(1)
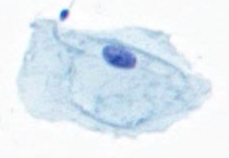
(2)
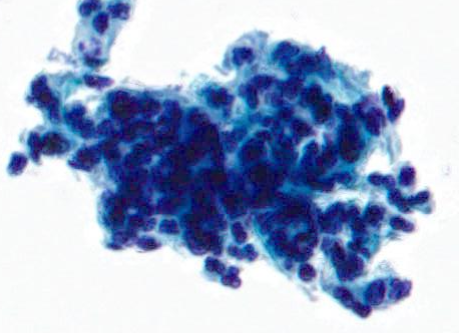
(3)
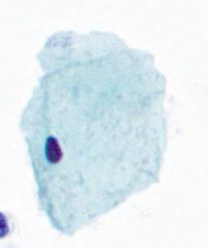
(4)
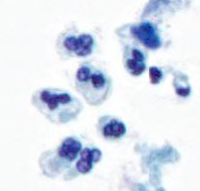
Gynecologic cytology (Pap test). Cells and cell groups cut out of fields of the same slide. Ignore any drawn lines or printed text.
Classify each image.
Image 1: intermediate squamous cell(s)
Image 2: neutrophil(s)
Image 3: superficial squamous cell(s)
Image 4: neutrophil(s)